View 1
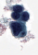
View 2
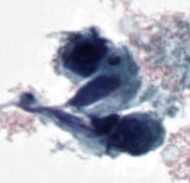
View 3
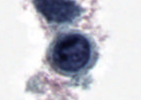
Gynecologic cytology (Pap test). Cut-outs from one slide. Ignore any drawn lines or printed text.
{"view_1": "adenocarcinoma, NOS", "view_2": "adenocarcinoma, NOS", "view_3": "atypical glandular cells, NOS"}